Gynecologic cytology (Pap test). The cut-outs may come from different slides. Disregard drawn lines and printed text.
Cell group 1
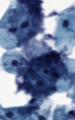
Finding: shift in flora suggestive of bacterial vaginosis
Category: organism
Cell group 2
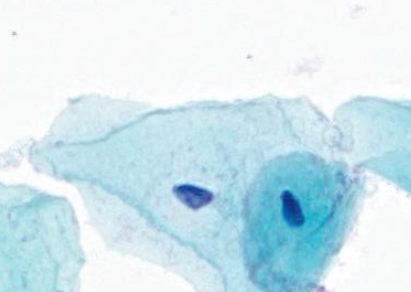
Finding: superficial squamous cell(s)
Category: normal cellular component
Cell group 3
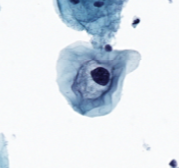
Finding: low-grade squamous intraepithelial lesion (LSIL)
Category: epithelial cell abnormality, squamous
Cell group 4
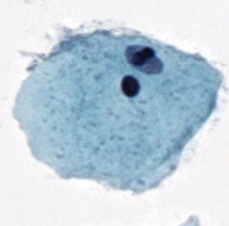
Finding: superficial squamous cell(s)
Category: normal cellular component
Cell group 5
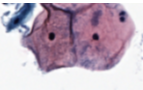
Finding: superficial squamous cell(s)
Category: normal cellular component